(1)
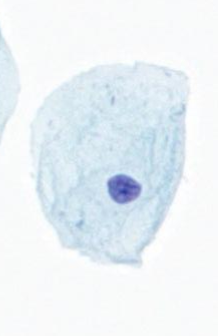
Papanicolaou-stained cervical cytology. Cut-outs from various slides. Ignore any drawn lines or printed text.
Read as intermediate squamous cell(s).
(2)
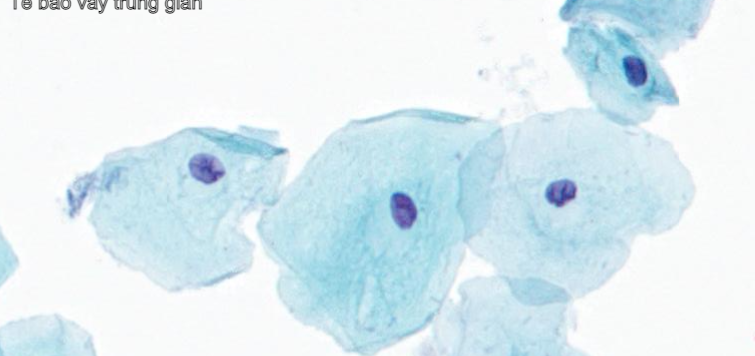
Intermediate squamous cell(s). Category: normal cellular component.
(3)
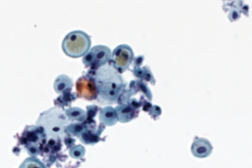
Seen here: parabasal cell(s) (category: normal cellular component).
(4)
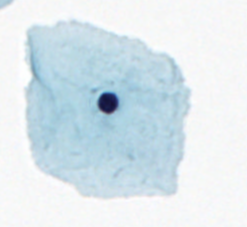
The finding here is superficial squamous cell(s).
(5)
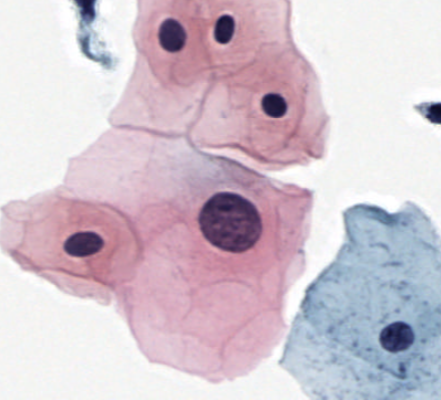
Read as ASC-US.
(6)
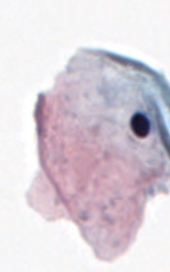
This shows superficial squamous cell(s).